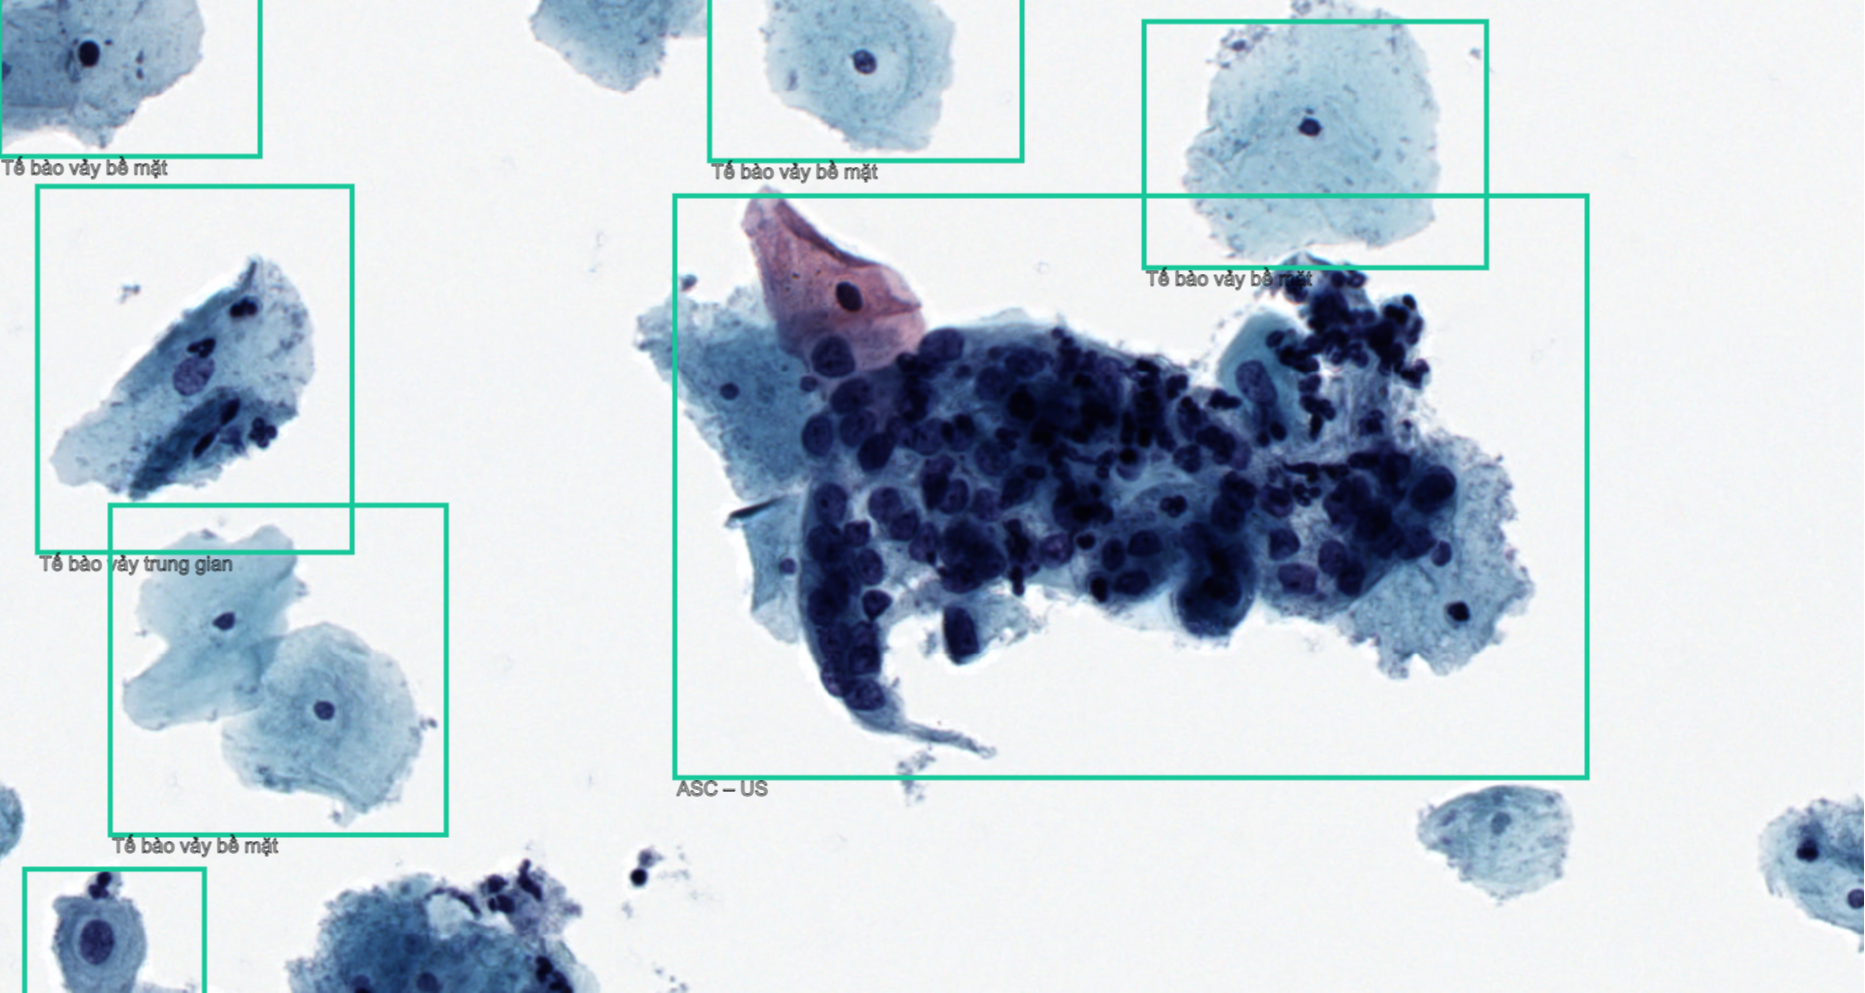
Papanicolaou-stained cervical cytology.
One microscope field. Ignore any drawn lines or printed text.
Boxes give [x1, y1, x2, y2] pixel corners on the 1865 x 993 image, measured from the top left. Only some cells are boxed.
Superficial squamous cell(s) at [0, 0, 261, 157]
Superficial squamous cell(s) at [112, 527, 457, 833]
Endocervical cell(s) at [668, 287, 1515, 744]
Intermediate squamous cell(s) at [710, 0, 1023, 161]
Superficial squamous cell(s) at [1150, 9, 1516, 261]